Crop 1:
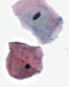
Pap test, light microscopy.
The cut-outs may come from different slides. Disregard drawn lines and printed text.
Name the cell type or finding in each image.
The finding here is superficial squamous cell(s).
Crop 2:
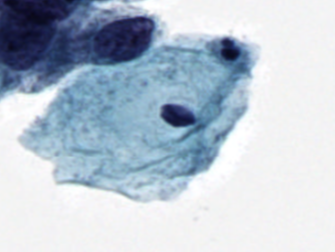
Intermediate squamous cell(s). Category: normal cellular component.
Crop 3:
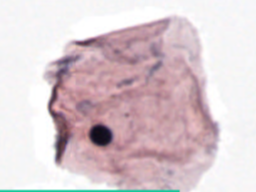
Interpretation: superficial squamous cell(s).